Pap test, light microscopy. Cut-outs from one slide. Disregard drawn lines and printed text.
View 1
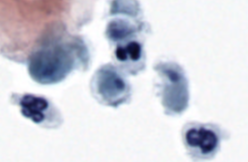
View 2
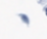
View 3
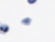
View 1: Trichomonas vaginalis
View 2: Trichomonas vaginalis
View 3: Trichomonas vaginalis